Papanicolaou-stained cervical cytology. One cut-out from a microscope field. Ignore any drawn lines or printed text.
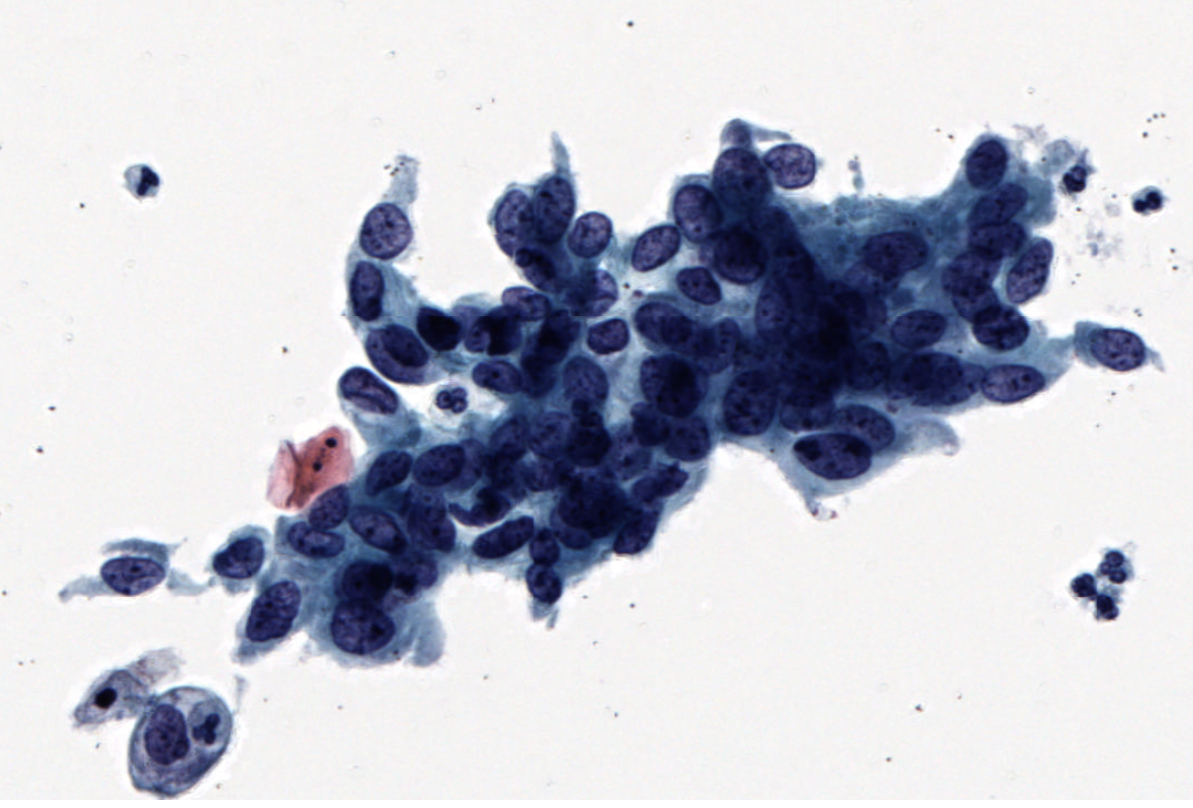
{"finding": "HSIL", "category": "epithelial cell abnormality, squamous"}